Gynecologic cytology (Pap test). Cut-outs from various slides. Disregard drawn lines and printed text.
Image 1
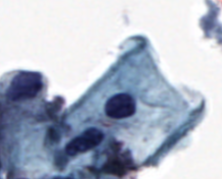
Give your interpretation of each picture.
Interpretation: intermediate squamous cell(s).
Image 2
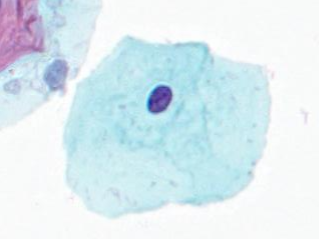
Read as intermediate squamous cell(s).
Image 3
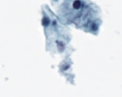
This shows Trichomonas vaginalis.